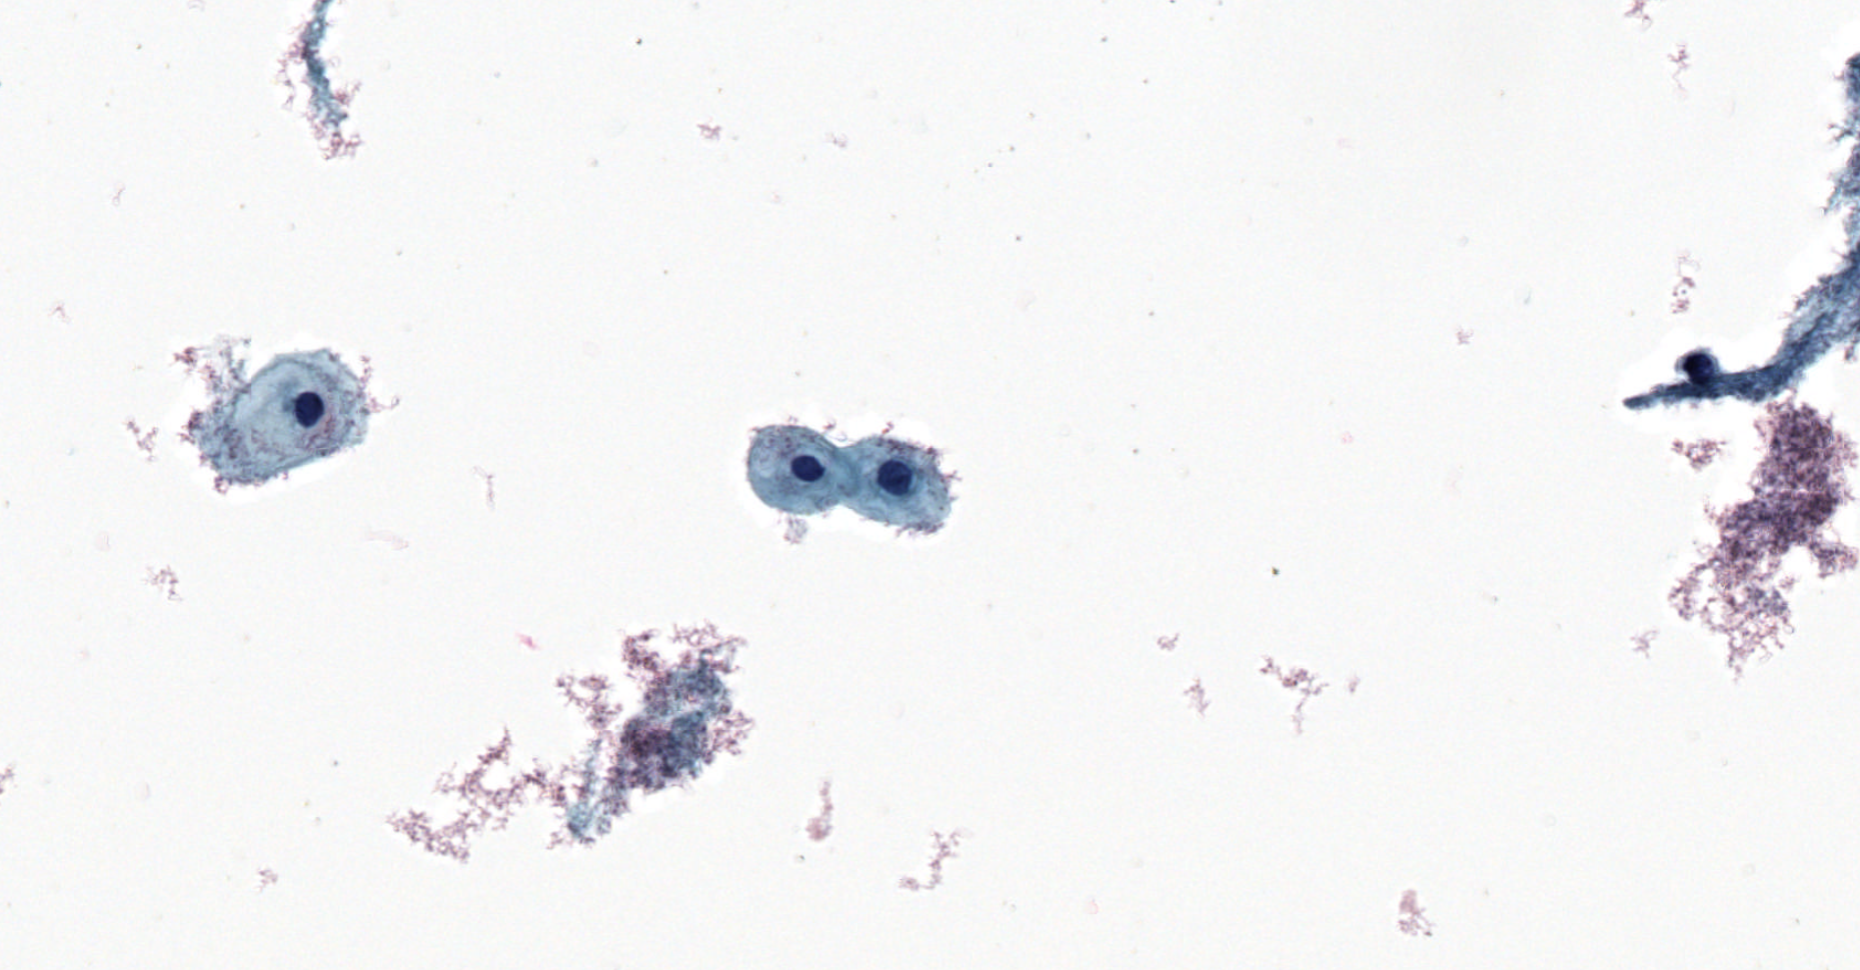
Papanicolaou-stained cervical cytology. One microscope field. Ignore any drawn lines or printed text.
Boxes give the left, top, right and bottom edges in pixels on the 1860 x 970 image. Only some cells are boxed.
1. Intermediate squamous cell(s): left=199, top=320, right=402, bottom=523
2. Intermediate squamous cell(s): left=717, top=340, right=1025, bottom=580